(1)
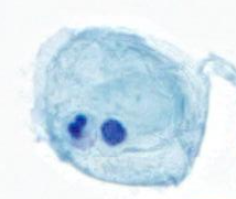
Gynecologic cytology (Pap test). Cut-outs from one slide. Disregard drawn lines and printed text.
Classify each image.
Seen here: intermediate squamous cell(s) (category: normal cellular component).
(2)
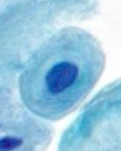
The finding here is parabasal cell(s).